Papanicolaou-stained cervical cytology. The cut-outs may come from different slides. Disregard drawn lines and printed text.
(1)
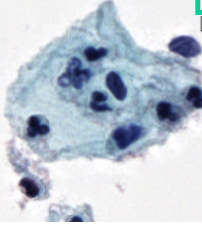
Finding: intermediate squamous cell(s)
Category: normal cellular component
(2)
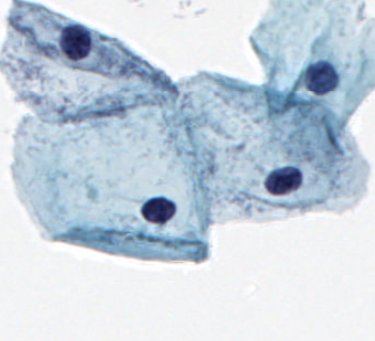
Finding: intermediate squamous cell(s)
Category: normal cellular component
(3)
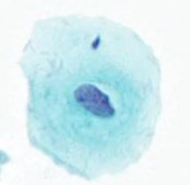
Finding: intermediate squamous cell(s)
Category: normal cellular component
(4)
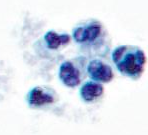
Finding: polymorphonuclear neutrophil(s)
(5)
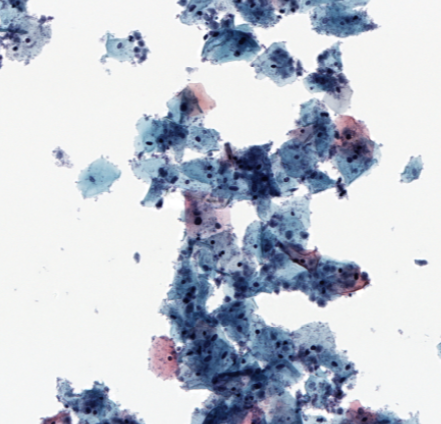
Finding: Gardnerella vaginalis
Category: organism
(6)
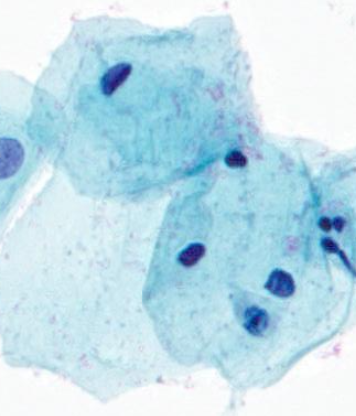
Finding: superficial squamous cell(s)
Category: normal cellular component
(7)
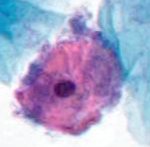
Finding: Gardnerella vaginalis
Category: organism
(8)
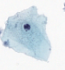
Finding: superficial squamous cell(s)
Category: normal cellular component